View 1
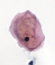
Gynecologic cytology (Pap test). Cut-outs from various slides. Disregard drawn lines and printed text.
Finding: superficial squamous cell(s)
Category: normal cellular component
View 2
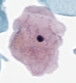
Finding: superficial squamous cell(s)
Category: normal cellular component
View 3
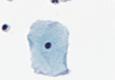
Finding: superficial squamous cell(s)
Category: normal cellular component